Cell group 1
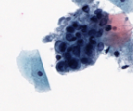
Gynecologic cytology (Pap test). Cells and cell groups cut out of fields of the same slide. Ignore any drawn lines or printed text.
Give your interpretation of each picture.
Interpretation: endocervical cell(s).
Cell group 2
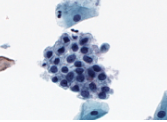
Endocervical cell(s).
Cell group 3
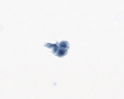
Read as Trichomonas vaginalis.